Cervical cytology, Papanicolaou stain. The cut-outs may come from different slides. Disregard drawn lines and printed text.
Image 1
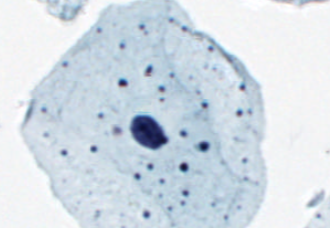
Finding: intermediate squamous cell(s)
Category: normal cellular component
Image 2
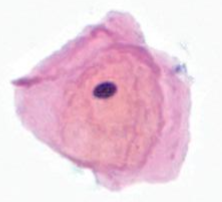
Finding: superficial squamous cell(s)
Category: normal cellular component